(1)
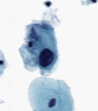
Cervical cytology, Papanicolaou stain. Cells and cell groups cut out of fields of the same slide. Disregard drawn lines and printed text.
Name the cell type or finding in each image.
Interpretation: LSIL.
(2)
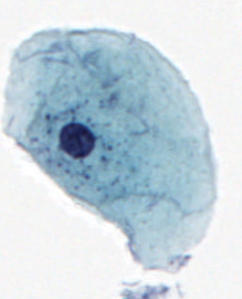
The finding here is intermediate squamous cell(s).
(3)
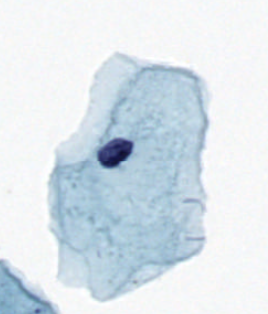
Intermediate squamous cell(s).
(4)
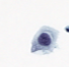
This shows atypical squamous cells of undetermined significance (ASC-US).
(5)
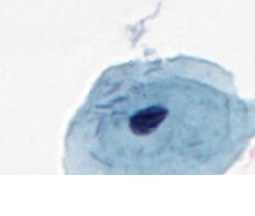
Intermediate squamous cell(s).